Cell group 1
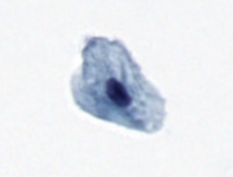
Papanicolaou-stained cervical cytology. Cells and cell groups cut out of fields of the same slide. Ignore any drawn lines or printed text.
Finding: superficial squamous cell(s)
Category: normal cellular component
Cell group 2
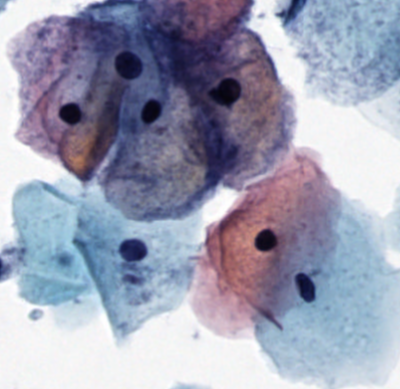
Finding: superficial squamous cell(s)
Category: normal cellular component
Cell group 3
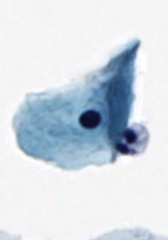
Finding: superficial squamous cell(s)
Category: normal cellular component
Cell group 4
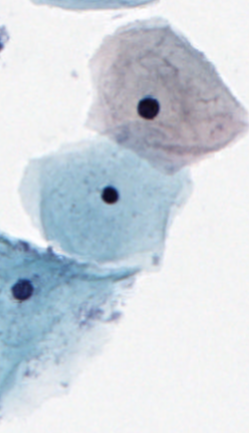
Finding: superficial squamous cell(s)
Category: normal cellular component
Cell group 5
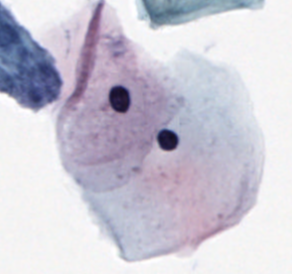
Finding: superficial squamous cell(s)
Category: normal cellular component
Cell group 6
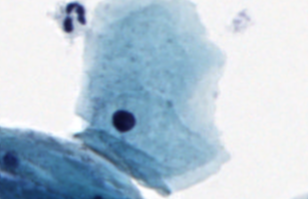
Finding: superficial squamous cell(s)
Category: normal cellular component